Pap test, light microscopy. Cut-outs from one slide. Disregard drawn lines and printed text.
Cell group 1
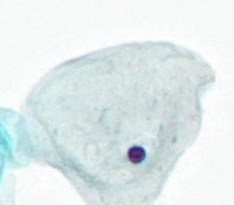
Seen here: superficial squamous cell(s) (category: normal cellular component).
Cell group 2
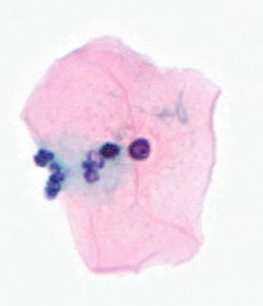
The finding here is superficial squamous cell(s).
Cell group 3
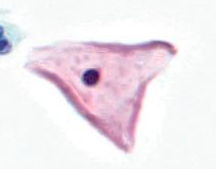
Interpretation: superficial squamous cell(s).
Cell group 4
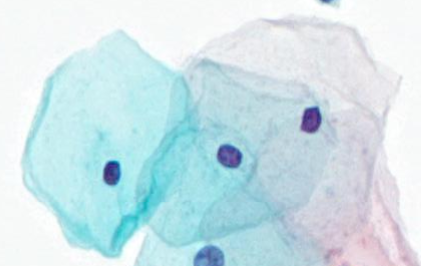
Read as intermediate squamous cell(s).
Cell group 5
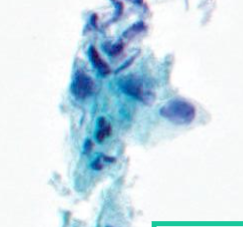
Seen here: low-grade squamous intraepithelial lesion (LSIL) (category: epithelial cell abnormality, squamous).
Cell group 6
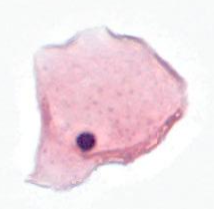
Seen here: superficial squamous cell(s) (category: normal cellular component).